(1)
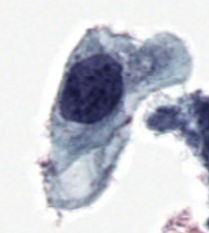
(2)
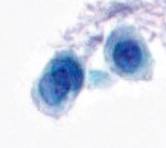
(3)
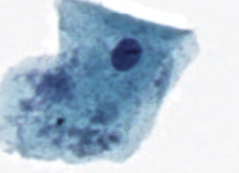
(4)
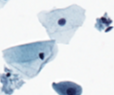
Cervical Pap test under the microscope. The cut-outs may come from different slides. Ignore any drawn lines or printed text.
{"image_1": "HSIL", "image_2": "HSIL", "image_3": "intermediate squamous cell(s)", "image_4": "superficial squamous cell(s)"}